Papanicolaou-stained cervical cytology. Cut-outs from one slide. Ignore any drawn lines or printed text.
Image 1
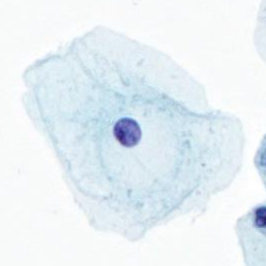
The finding here is intermediate squamous cell(s).
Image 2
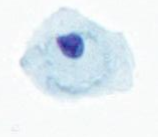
Seen here: intermediate squamous cell(s) (category: normal cellular component).
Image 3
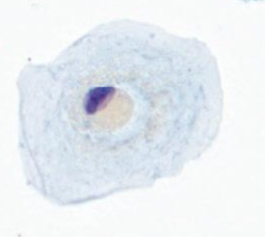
Superficial squamous cell(s).
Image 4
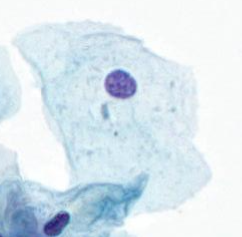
The finding here is intermediate squamous cell(s).
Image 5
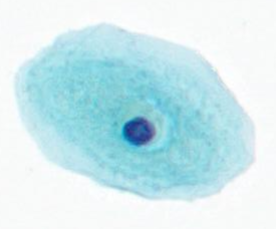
Superficial squamous cell(s).